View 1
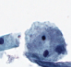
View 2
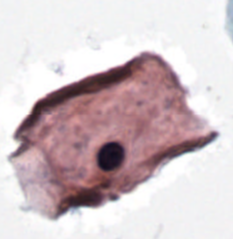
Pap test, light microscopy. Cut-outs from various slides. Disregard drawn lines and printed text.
View 1: shift in flora suggestive of bacterial vaginosis
View 2: superficial squamous cell(s)